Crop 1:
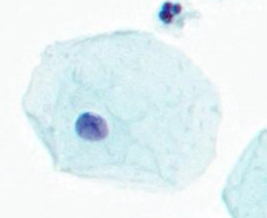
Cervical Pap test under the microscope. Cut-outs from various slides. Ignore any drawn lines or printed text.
Finding: intermediate squamous cell(s)
Category: normal cellular component
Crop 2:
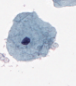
Finding: intermediate squamous cell(s)
Category: normal cellular component